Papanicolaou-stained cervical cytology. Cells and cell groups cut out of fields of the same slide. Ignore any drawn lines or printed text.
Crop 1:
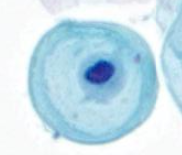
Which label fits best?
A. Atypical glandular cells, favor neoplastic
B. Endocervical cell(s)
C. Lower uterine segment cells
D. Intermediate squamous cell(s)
D. Intermediate squamous cell(s)
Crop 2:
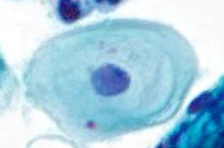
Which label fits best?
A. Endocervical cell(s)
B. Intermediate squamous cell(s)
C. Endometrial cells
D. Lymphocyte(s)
B. Intermediate squamous cell(s)
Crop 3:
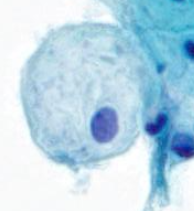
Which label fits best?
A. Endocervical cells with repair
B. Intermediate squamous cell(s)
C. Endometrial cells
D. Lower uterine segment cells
B. Intermediate squamous cell(s)